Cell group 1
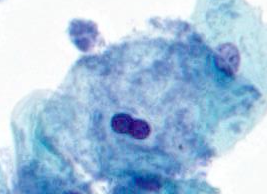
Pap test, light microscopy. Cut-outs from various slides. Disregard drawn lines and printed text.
The finding here is Gardnerella vaginalis (shift in flora suggestive of bacterial vaginosis).
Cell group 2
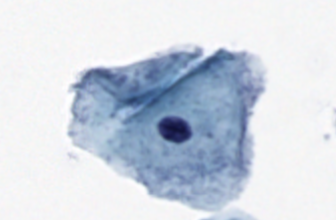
Read as superficial squamous cell(s).
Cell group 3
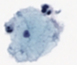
Intermediate squamous cell(s).
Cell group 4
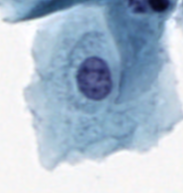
Intermediate squamous cell(s). Category: normal cellular component.
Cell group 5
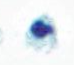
The finding here is neutrophil(s).
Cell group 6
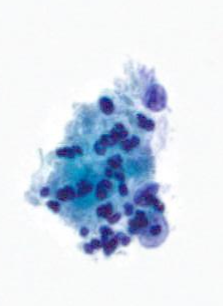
Read as neutrophil(s).